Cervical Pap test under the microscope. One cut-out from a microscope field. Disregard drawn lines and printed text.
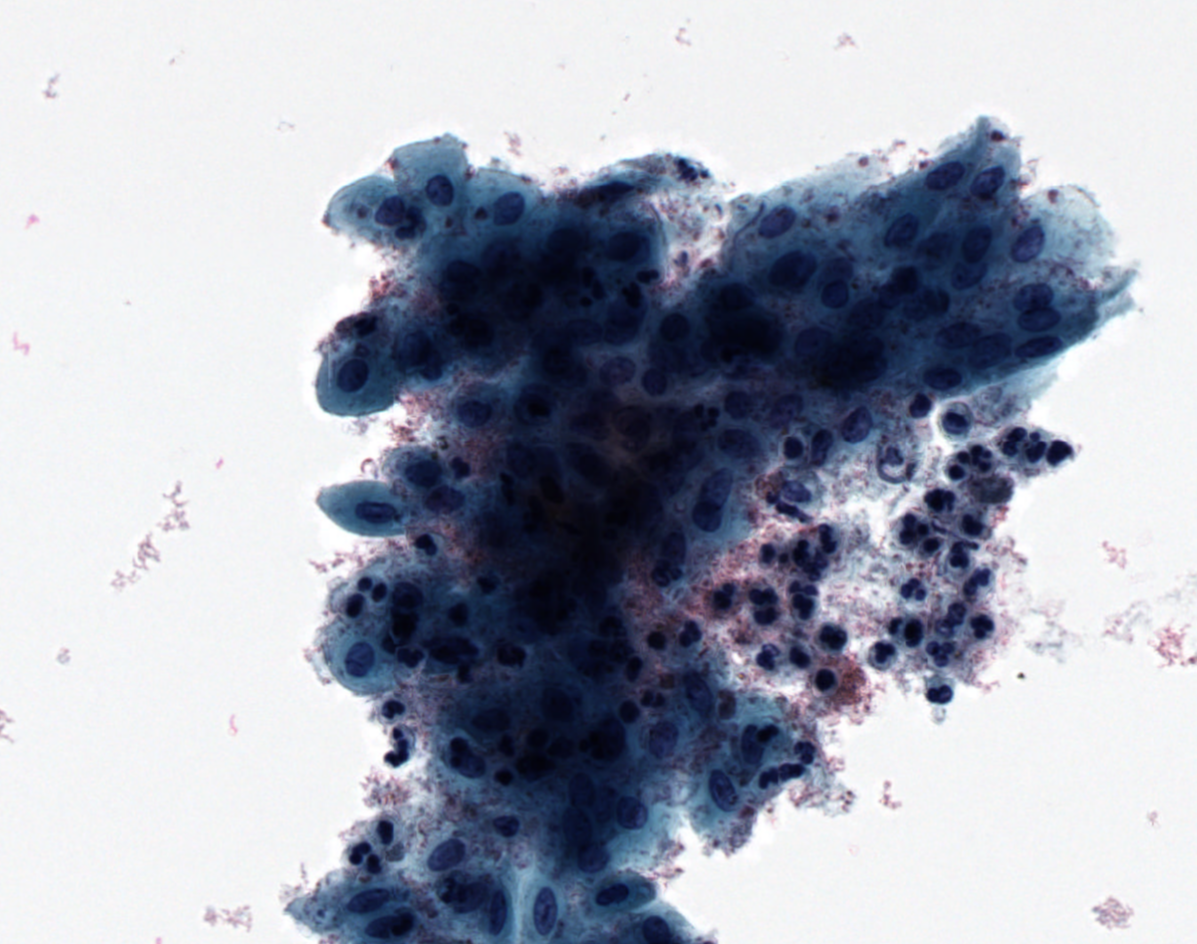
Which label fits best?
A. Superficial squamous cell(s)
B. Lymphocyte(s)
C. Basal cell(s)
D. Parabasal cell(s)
D. Parabasal cell(s)